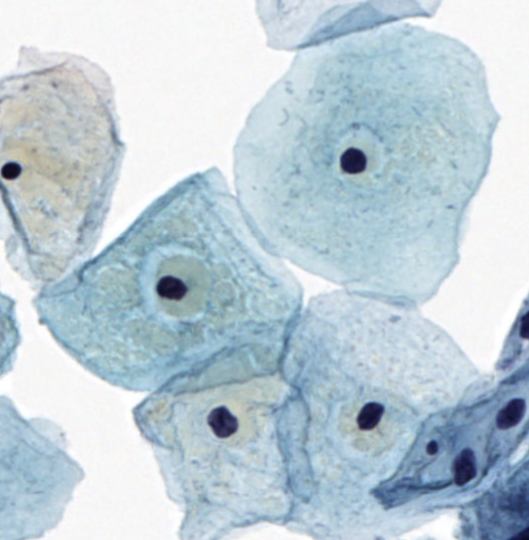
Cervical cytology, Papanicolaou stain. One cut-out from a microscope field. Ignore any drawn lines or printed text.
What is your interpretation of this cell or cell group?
Read as intermediate squamous cell(s).